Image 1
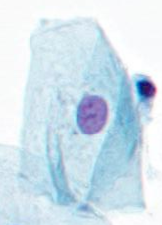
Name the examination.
Cervical cytology, Papanicolaou stain.
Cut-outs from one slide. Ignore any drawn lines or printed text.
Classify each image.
This shows intermediate squamous cell(s).
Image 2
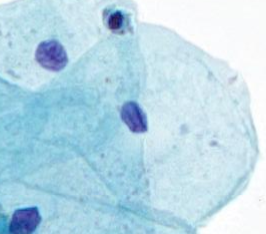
Read as superficial squamous cell(s).
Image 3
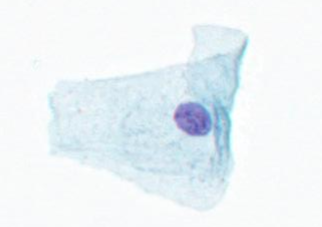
Read as intermediate squamous cell(s).
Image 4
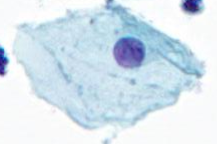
Seen here: intermediate squamous cell(s) (category: normal cellular component).
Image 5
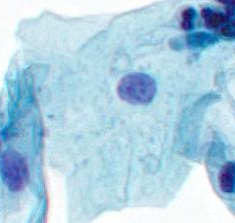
The finding here is intermediate squamous cell(s).
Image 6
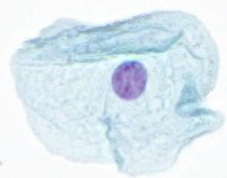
This shows intermediate squamous cell(s).
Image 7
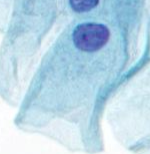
Read as intermediate squamous cell(s).
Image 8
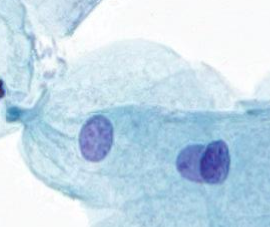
Interpretation: intermediate squamous cell(s).